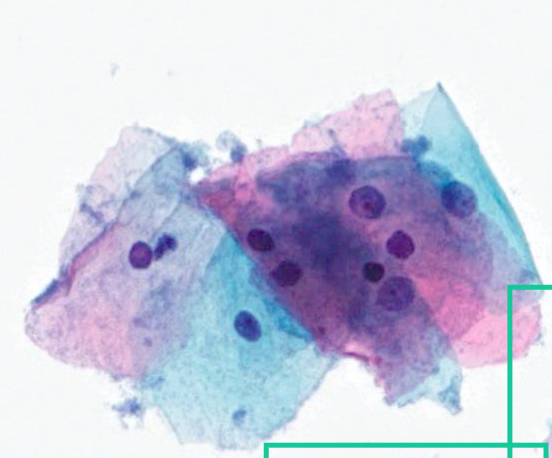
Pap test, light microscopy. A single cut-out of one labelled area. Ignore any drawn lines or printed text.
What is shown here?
Superficial squamous cell(s).